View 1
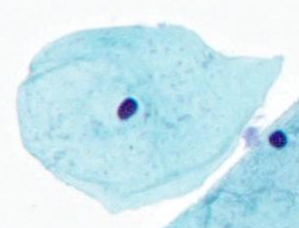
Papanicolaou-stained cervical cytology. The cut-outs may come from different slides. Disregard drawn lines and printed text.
Seen here: superficial squamous cell(s) (category: normal cellular component).
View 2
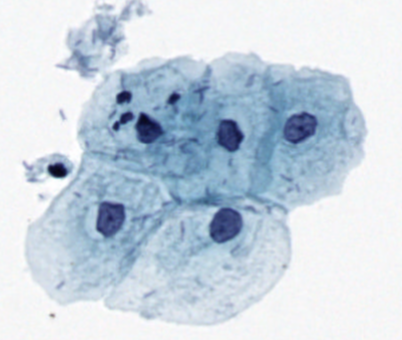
Intermediate squamous cell(s). Category: normal cellular component.